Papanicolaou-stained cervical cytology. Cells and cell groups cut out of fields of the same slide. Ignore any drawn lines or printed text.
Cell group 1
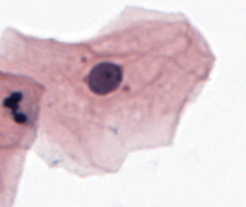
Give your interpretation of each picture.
The finding here is intermediate squamous cell(s).
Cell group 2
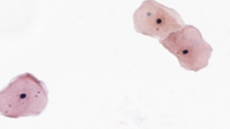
Superficial squamous cell(s). Category: normal cellular component.
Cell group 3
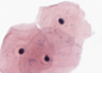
Superficial squamous cell(s).